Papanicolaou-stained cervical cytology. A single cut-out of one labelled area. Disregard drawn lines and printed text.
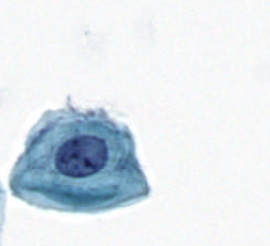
Parabasal cell(s).